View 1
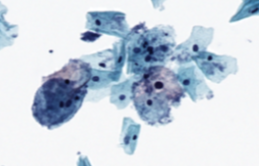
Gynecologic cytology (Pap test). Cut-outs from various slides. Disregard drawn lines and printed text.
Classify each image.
This shows Gardnerella vaginalis (shift in flora suggestive of bacterial vaginosis).
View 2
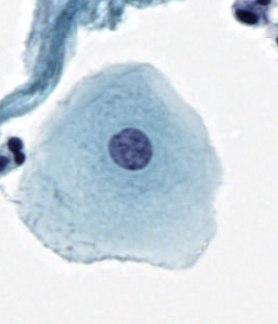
Intermediate squamous cell(s). Category: normal cellular component.
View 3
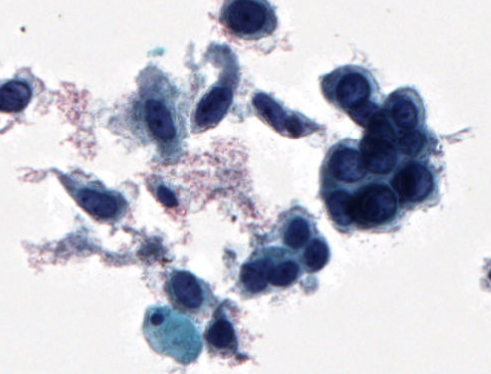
Interpretation: squamous cell carcinoma.